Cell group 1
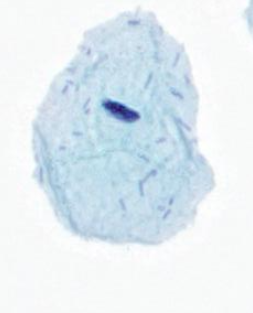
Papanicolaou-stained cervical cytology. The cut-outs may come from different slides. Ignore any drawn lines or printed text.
Superficial squamous cell(s).
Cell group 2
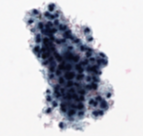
The finding here is polymorphonuclear neutrophil(s).
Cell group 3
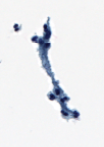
Polymorphonuclear neutrophil(s).
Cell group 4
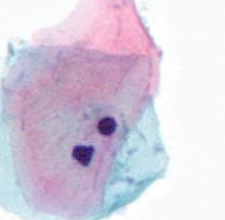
Superficial squamous cell(s).
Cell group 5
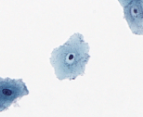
Interpretation: squamous cell(s) with a perinuclear halo.
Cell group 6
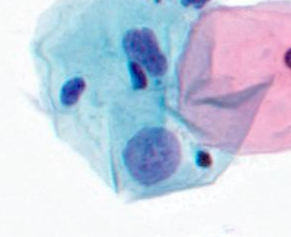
This shows low-grade squamous intraepithelial lesion (LSIL).
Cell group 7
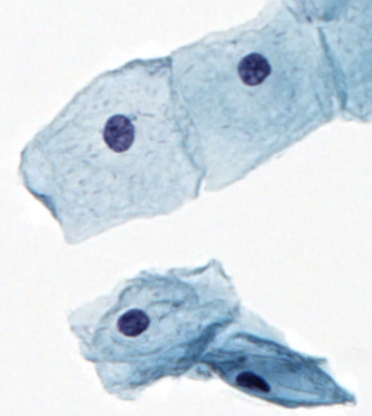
The finding here is intermediate squamous cell(s).
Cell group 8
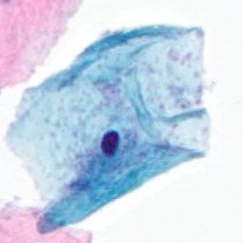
Superficial squamous cell(s). Category: normal cellular component.